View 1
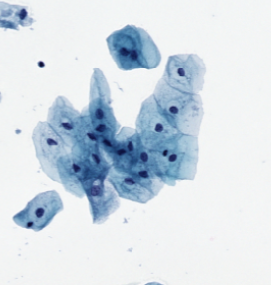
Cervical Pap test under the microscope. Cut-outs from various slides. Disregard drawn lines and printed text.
{"finding": "intermediate squamous cell(s)", "category": "normal cellular component"}
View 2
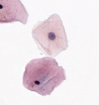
{"finding": "superficial squamous cell(s)", "category": "normal cellular component"}
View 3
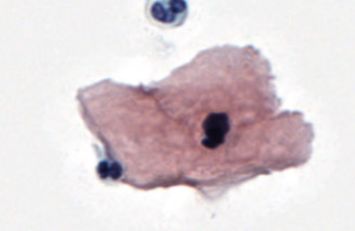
{"finding": "superficial squamous cell(s)", "category": "normal cellular component"}
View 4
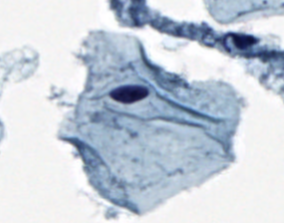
{"finding": "superficial squamous cell(s)", "category": "normal cellular component"}
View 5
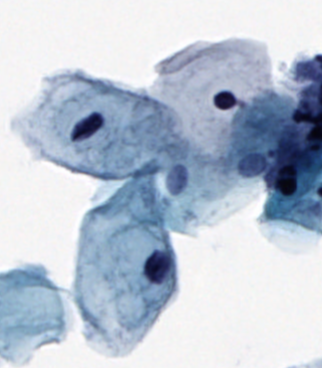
{"finding": "superficial squamous cell(s)", "category": "normal cellular component"}